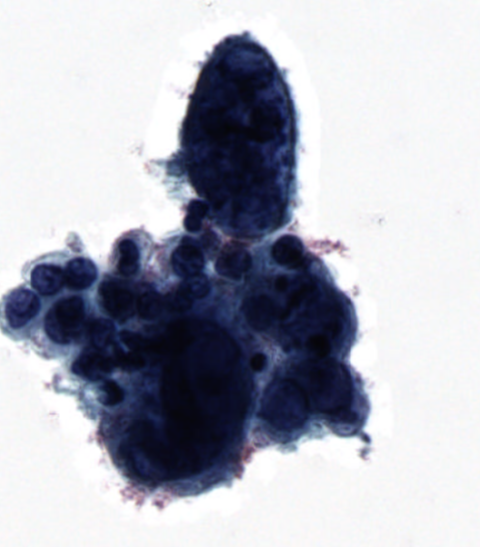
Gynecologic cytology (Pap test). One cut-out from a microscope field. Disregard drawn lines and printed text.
Read as high-grade squamous intraepithelial lesion (HSIL).